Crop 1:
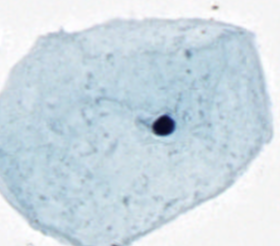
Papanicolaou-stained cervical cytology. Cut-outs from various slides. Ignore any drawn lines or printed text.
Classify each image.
The finding here is superficial squamous cell(s).
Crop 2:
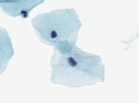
Intermediate squamous cell(s).
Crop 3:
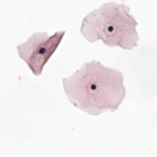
This shows superficial squamous cell(s).
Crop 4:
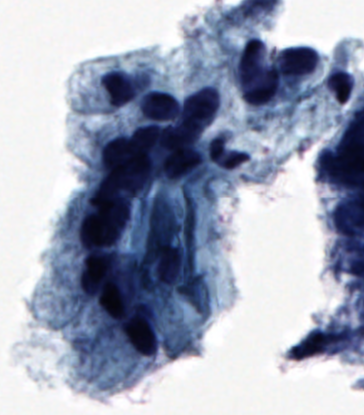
Read as endocervical cell(s).
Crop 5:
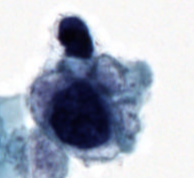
The finding here is high-grade squamous intraepithelial lesion (HSIL).
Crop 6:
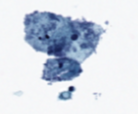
The finding here is shift in flora suggestive of bacterial vaginosis.
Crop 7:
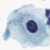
Seen here: LSIL (category: epithelial cell abnormality, squamous).
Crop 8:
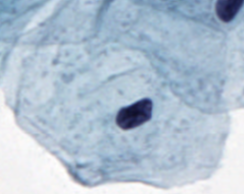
Read as superficial squamous cell(s).